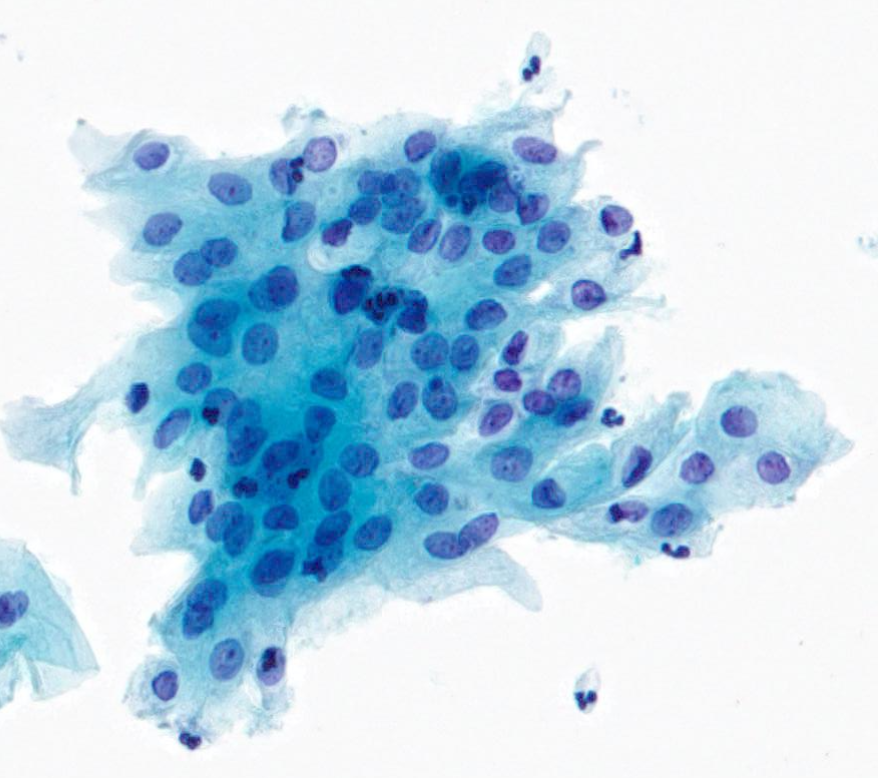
Gynecologic cytology (Pap test).
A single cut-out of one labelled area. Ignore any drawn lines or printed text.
Finding: intermediate squamous cell(s)
Category: normal cellular component